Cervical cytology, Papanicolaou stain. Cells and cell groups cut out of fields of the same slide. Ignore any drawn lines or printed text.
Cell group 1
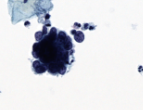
The finding here is high-grade squamous intraepithelial lesion (HSIL).
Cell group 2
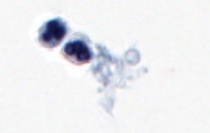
The finding here is neutrophil(s).
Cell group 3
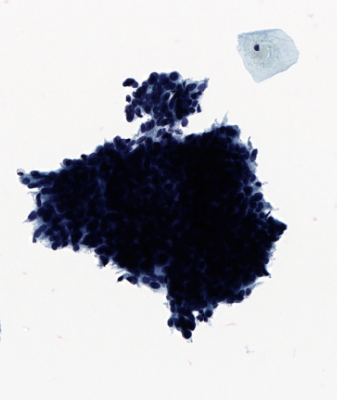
This shows atypical squamous cells, cannot exclude HSIL (ASC-H).